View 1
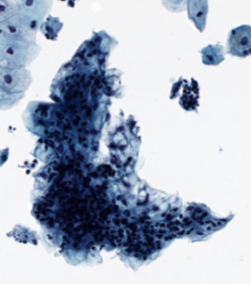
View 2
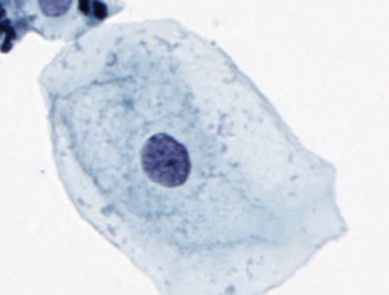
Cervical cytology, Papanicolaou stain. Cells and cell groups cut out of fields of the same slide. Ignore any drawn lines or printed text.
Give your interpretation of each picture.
View 1: squamous cell(s) with repair
View 2: intermediate squamous cell(s)